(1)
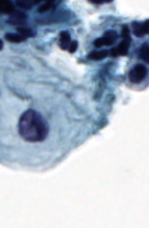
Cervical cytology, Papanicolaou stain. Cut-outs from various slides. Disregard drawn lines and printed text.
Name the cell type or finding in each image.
Intermediate squamous cell(s). Category: normal cellular component.
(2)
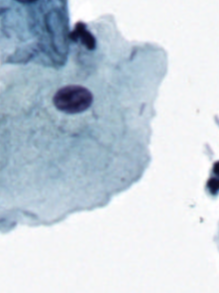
Intermediate squamous cell(s).
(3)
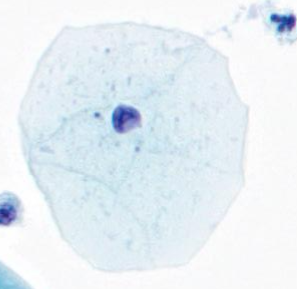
Interpretation: superficial squamous cell(s).